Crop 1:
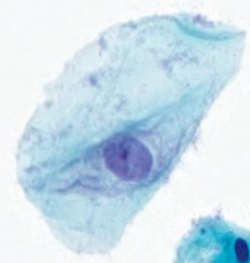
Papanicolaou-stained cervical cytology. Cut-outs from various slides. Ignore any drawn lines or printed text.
Intermediate squamous cell(s). Category: normal cellular component.
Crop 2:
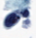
The finding here is HSIL.
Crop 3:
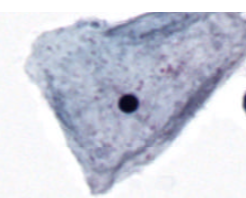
Superficial squamous cell(s).
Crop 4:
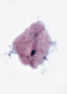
This shows superficial squamous cell(s).
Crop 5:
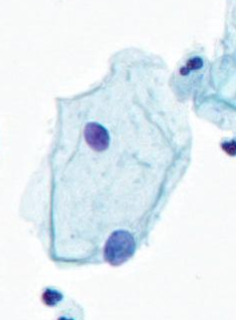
Seen here: intermediate squamous cell(s) (category: normal cellular component).